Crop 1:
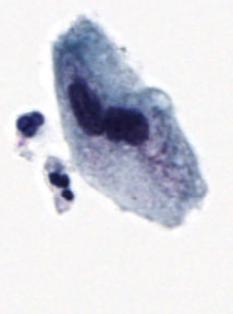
Cervical Pap test under the microscope.
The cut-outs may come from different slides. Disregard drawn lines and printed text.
{"finding": "LSIL", "category": "epithelial cell abnormality, squamous"}
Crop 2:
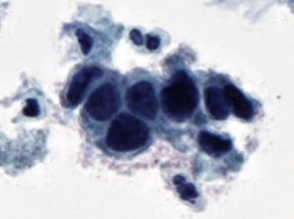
{"finding": "atypical glandular cells, favor neoplastic", "category": "epithelial cell abnormality, glandular"}